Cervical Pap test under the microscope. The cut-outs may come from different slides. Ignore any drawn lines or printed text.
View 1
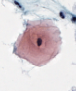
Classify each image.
This shows superficial squamous cell(s).
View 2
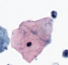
Seen here: superficial squamous cell(s) (category: normal cellular component).
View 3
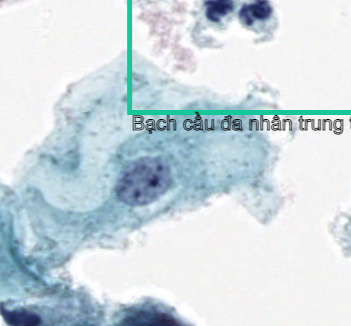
Gardnerella vaginalis (shift in flora suggestive of bacterial vaginosis).
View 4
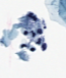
Read as polymorphonuclear neutrophil(s).
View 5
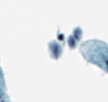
Seen here: Trichomonas vaginalis (category: organism).
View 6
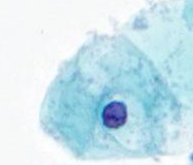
This shows intermediate squamous cell(s).